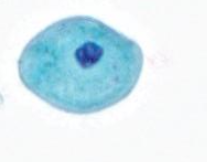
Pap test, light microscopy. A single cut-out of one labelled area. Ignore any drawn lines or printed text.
Finding: squamous metaplasia
Category: non-neoplastic finding